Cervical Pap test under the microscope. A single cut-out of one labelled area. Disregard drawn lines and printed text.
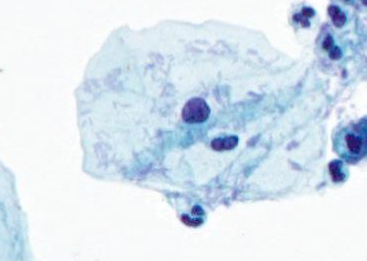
Intermediate squamous cell(s).